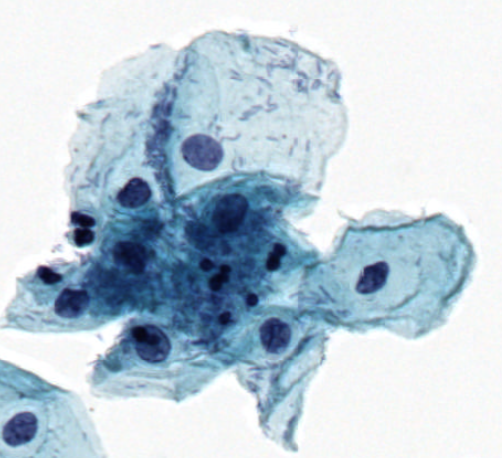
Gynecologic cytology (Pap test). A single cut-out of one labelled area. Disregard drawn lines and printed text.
{"finding": "ASC-US", "category": "epithelial cell abnormality, squamous"}